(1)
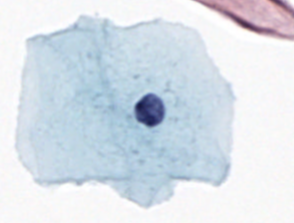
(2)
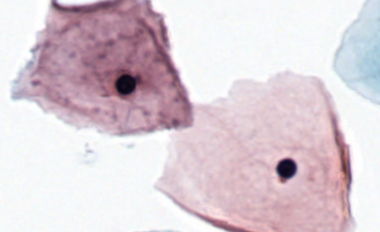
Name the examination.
Gynecologic cytology (Pap test).
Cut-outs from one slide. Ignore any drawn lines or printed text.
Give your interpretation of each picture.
Image 1: intermediate squamous cell(s)
Image 2: superficial squamous cell(s)